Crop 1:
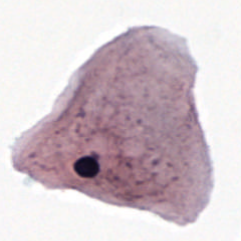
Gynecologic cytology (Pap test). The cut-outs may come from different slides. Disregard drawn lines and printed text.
Finding: superficial squamous cell(s)
Category: normal cellular component
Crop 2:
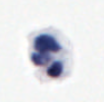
Finding: neutrophil(s)
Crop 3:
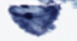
Finding: Gardnerella vaginalis (shift in flora suggestive of bacterial vaginosis)
Category: organism
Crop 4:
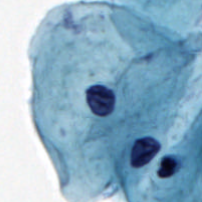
Finding: intermediate squamous cell(s)
Category: normal cellular component
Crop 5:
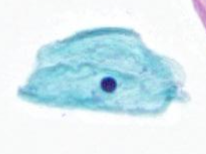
Finding: intermediate squamous cell(s)
Category: normal cellular component
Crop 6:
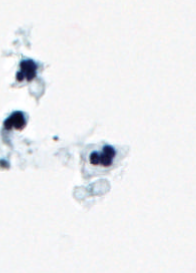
Finding: neutrophil(s)